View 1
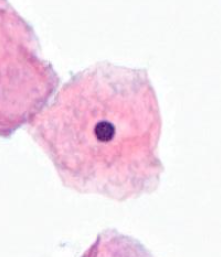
Gynecologic cytology (Pap test).
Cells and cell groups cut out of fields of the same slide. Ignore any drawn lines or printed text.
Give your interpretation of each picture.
Interpretation: superficial squamous cell(s).
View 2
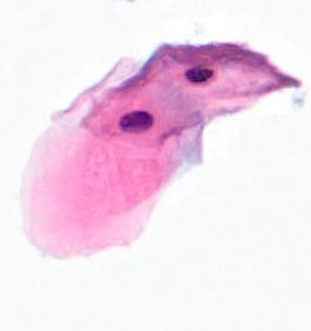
Interpretation: superficial squamous cell(s).
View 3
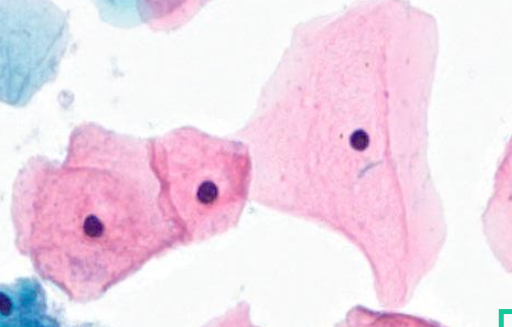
Seen here: superficial squamous cell(s) (category: normal cellular component).
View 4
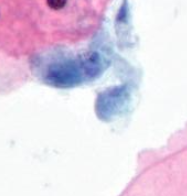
This shows Trichomonas vaginalis.
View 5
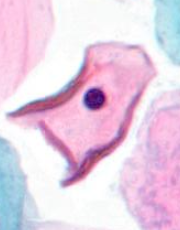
Read as superficial squamous cell(s).
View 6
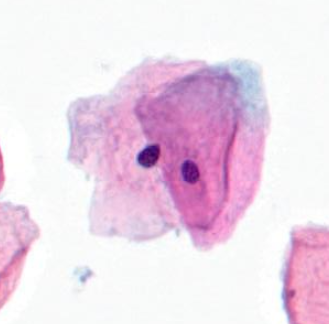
Interpretation: superficial squamous cell(s).
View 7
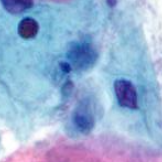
Interpretation: Trichomonas vaginalis.
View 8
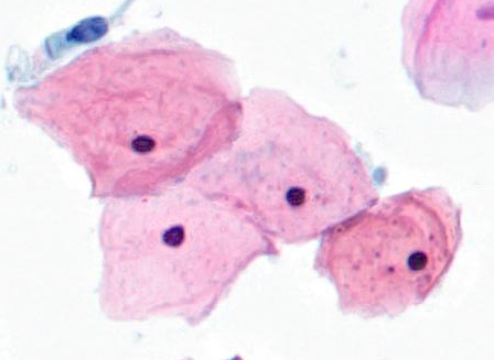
Interpretation: superficial squamous cell(s).